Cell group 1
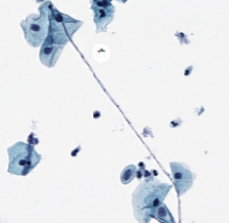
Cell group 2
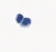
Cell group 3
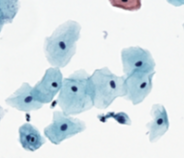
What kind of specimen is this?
Papanicolaou-stained cervical cytology.
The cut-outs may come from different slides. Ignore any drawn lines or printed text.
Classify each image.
Cell group 1: fungal organisms morphologically consistent with Candida spp.
Cell group 2: polymorphonuclear neutrophil(s)
Cell group 3: intermediate squamous cell(s)